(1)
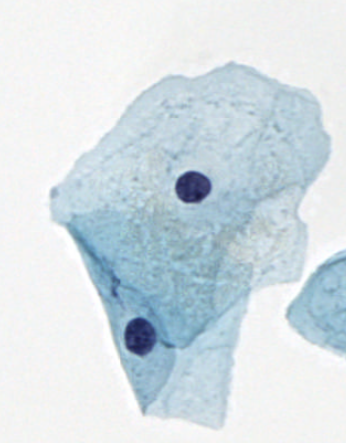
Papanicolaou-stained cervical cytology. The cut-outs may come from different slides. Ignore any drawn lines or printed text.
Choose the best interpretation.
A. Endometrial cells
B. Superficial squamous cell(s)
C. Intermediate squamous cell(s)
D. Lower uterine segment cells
C. Intermediate squamous cell(s)
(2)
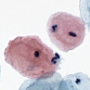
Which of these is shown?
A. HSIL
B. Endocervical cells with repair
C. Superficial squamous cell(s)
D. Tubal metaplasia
C. Superficial squamous cell(s)